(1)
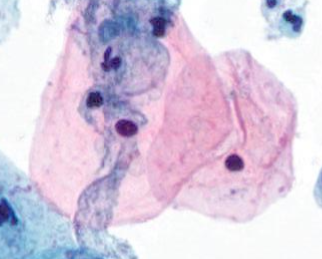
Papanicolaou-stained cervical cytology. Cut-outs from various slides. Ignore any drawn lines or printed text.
Seen here: superficial squamous cell(s) (category: normal cellular component).
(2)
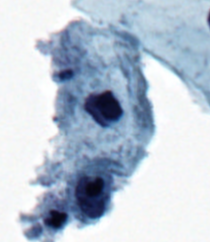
Shift in flora suggestive of bacterial vaginosis. Category: organism.